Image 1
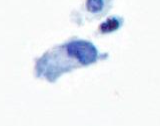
Gynecologic cytology (Pap test).
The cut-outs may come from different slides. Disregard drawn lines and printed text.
Seen here: endocervical glandular cell(s) (category: normal cellular component).
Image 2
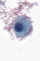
Read as squamous metaplasia.
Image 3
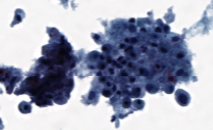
Read as parabasal cell(s).
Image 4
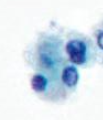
This shows Trichomonas vaginalis.
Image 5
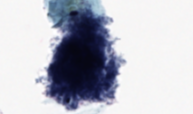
Read as Gardnerella vaginalis.